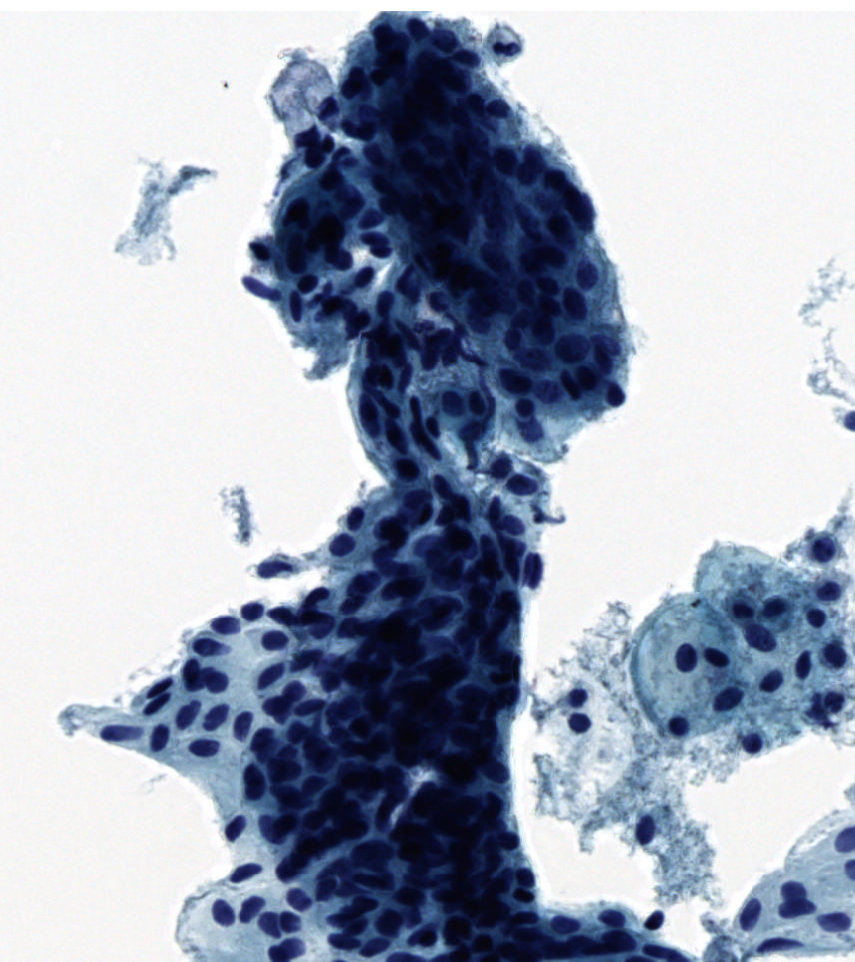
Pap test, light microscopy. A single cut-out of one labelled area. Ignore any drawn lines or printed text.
Read as parabasal cell(s).